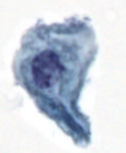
Cervical cytology, Papanicolaou stain.
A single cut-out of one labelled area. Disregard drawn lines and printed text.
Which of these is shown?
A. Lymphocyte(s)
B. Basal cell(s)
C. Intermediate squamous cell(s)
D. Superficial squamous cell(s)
C. Intermediate squamous cell(s)